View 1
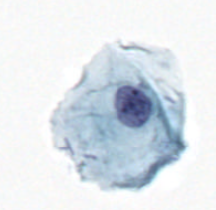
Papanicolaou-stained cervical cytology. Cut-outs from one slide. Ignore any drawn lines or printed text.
{"finding": "intermediate squamous cell(s)", "category": "normal cellular component"}
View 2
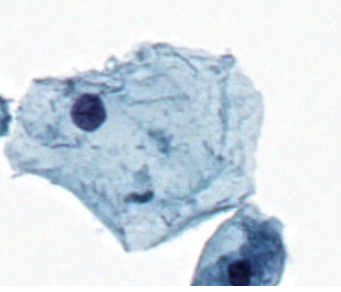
{"finding": "intermediate squamous cell(s)", "category": "normal cellular component"}
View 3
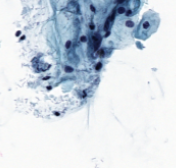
{"finding": "neutrophil(s)"}